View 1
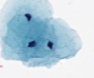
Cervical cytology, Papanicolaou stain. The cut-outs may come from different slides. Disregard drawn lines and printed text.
This shows intermediate squamous cell(s).
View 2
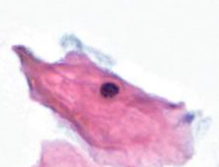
Read as superficial squamous cell(s).
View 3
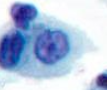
Seen here: HSIL (category: epithelial cell abnormality, squamous).
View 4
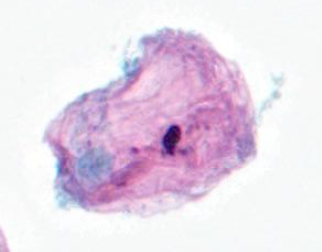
The finding here is superficial squamous cell(s).
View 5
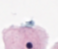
The finding here is Trichomonas vaginalis.